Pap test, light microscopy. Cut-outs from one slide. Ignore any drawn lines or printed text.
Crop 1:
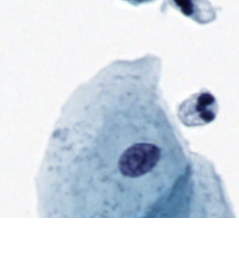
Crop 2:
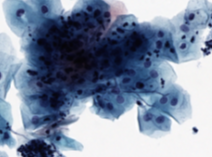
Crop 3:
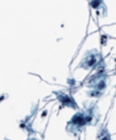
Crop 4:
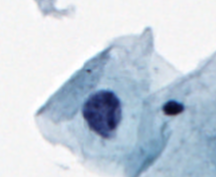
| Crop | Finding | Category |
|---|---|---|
| 1 | intermediate squamous cell(s) | normal cellular component |
| 2 | fungal organisms morphologically consistent with Candida spp. | organism |
| 3 | fungal organisms morphologically consistent with Candida spp. | organism |
| 4 | intermediate squamous cell(s) | normal cellular component |